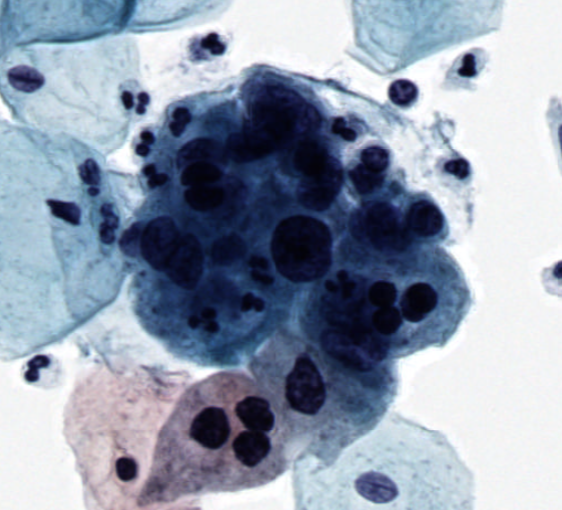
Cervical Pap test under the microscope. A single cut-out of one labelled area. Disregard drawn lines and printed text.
This shows atypical squamous cells, cannot exclude HSIL (ASC-H).